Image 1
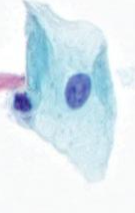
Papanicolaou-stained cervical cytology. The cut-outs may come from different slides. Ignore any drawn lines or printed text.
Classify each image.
Read as intermediate squamous cell(s).
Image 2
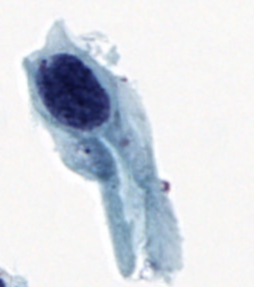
Seen here: atypical squamous cells, cannot exclude HSIL (ASC-H) (category: epithelial cell abnormality, squamous).
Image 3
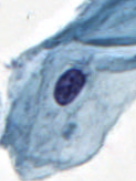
Interpretation: intermediate squamous cell(s).